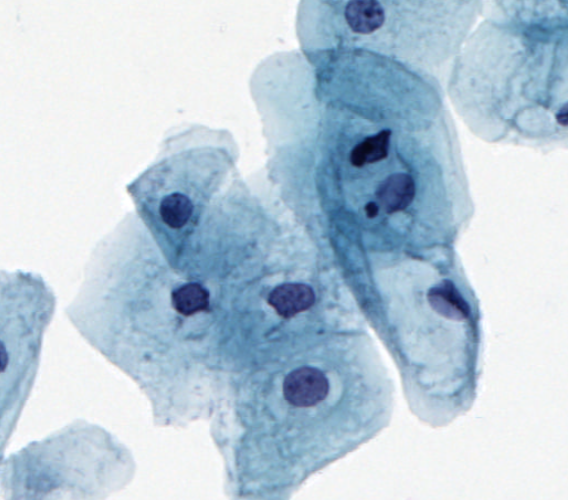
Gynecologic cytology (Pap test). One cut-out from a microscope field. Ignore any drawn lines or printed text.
Interpretation: intermediate squamous cell(s).